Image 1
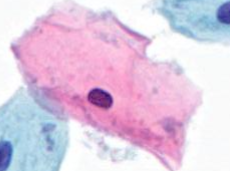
Cervical cytology, Papanicolaou stain.
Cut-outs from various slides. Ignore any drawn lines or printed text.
Finding: superficial squamous cell(s)
Category: normal cellular component
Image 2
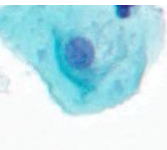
Finding: intermediate squamous cell(s)
Category: normal cellular component
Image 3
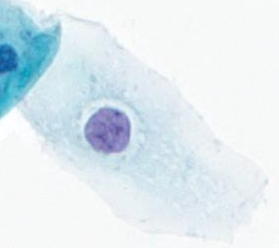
Finding: intermediate squamous cell(s)
Category: normal cellular component
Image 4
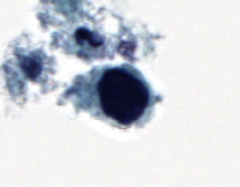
Finding: HSIL
Category: epithelial cell abnormality, squamous
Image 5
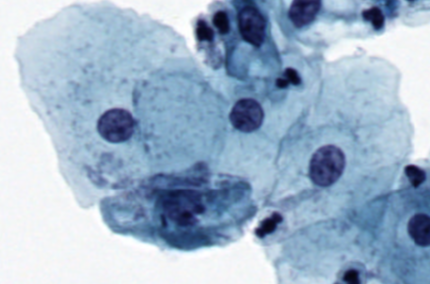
Finding: intermediate squamous cell(s)
Category: normal cellular component
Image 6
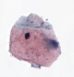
Finding: superficial squamous cell(s)
Category: normal cellular component
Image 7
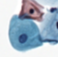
Finding: squamous metaplasia
Category: non-neoplastic finding
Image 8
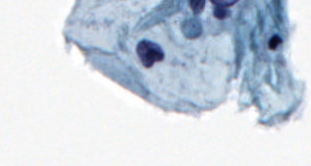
Finding: intermediate squamous cell(s)
Category: normal cellular component